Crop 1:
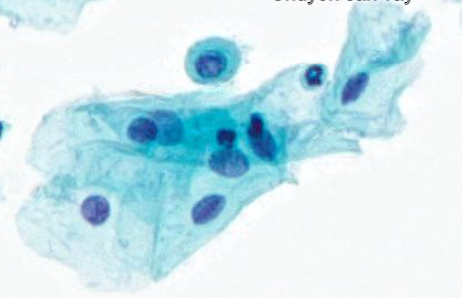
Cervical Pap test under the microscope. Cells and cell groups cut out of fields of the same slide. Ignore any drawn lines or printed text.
Seen here: intermediate squamous cell(s) (category: normal cellular component).
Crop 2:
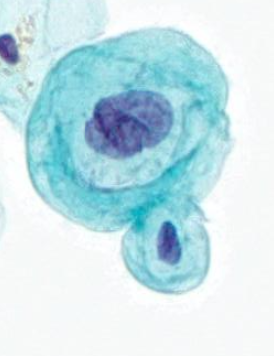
Seen here: low-grade squamous intraepithelial lesion (LSIL) (category: epithelial cell abnormality, squamous).